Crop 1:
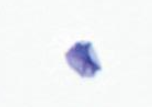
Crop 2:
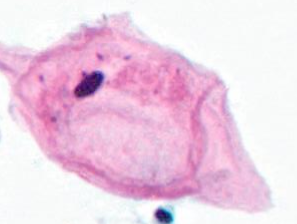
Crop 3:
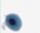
Gynecologic cytology (Pap test).
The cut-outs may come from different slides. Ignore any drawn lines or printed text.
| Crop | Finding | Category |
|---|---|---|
| 1 | lymphocyte(s) | - |
| 2 | superficial squamous cell(s) | normal cellular component |
| 3 | parabasal cell(s) | normal cellular component |